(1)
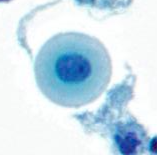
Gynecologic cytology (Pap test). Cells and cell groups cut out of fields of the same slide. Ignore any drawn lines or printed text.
Finding: parabasal cell(s)
Category: normal cellular component
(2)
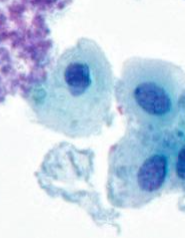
Finding: squamous metaplasia
Category: non-neoplastic finding
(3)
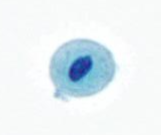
Finding: parabasal cell(s)
Category: normal cellular component